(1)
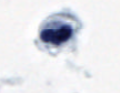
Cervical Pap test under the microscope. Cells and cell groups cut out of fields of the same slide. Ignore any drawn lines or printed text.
Polymorphonuclear neutrophil(s).
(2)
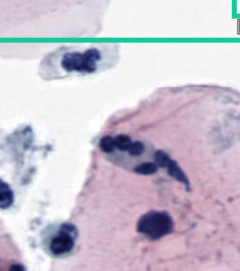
Interpretation: polymorphonuclear neutrophil(s).
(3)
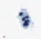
This shows polymorphonuclear neutrophil(s).
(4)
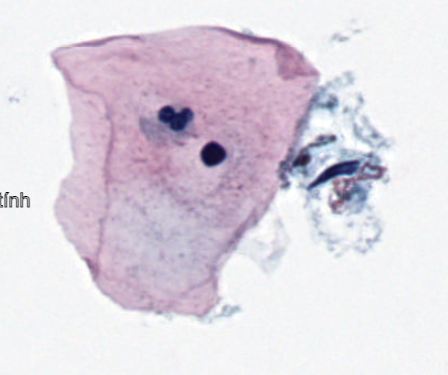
Superficial squamous cell(s). Category: normal cellular component.
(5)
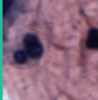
This shows polymorphonuclear neutrophil(s).